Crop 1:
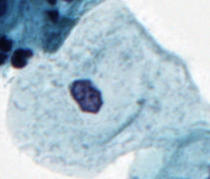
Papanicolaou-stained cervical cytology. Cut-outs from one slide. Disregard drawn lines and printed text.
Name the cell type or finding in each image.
Seen here: intermediate squamous cell(s) (category: normal cellular component).
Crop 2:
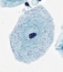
Intermediate squamous cell(s). Category: normal cellular component.
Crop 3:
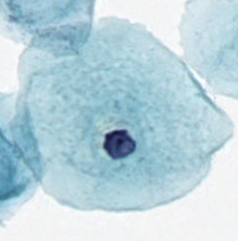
Interpretation: intermediate squamous cell(s).